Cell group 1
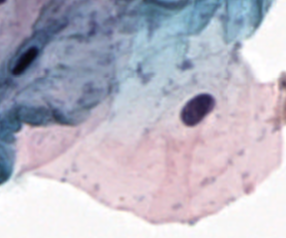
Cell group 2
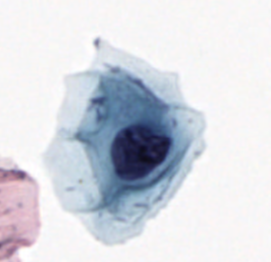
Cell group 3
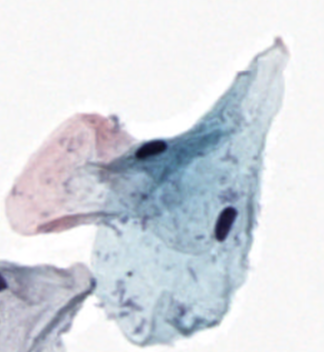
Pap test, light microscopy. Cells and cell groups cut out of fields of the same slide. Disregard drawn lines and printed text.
{"cell_group_1": "superficial squamous cell(s)", "cell_group_2": "LSIL", "cell_group_3": "superficial squamous cell(s)"}